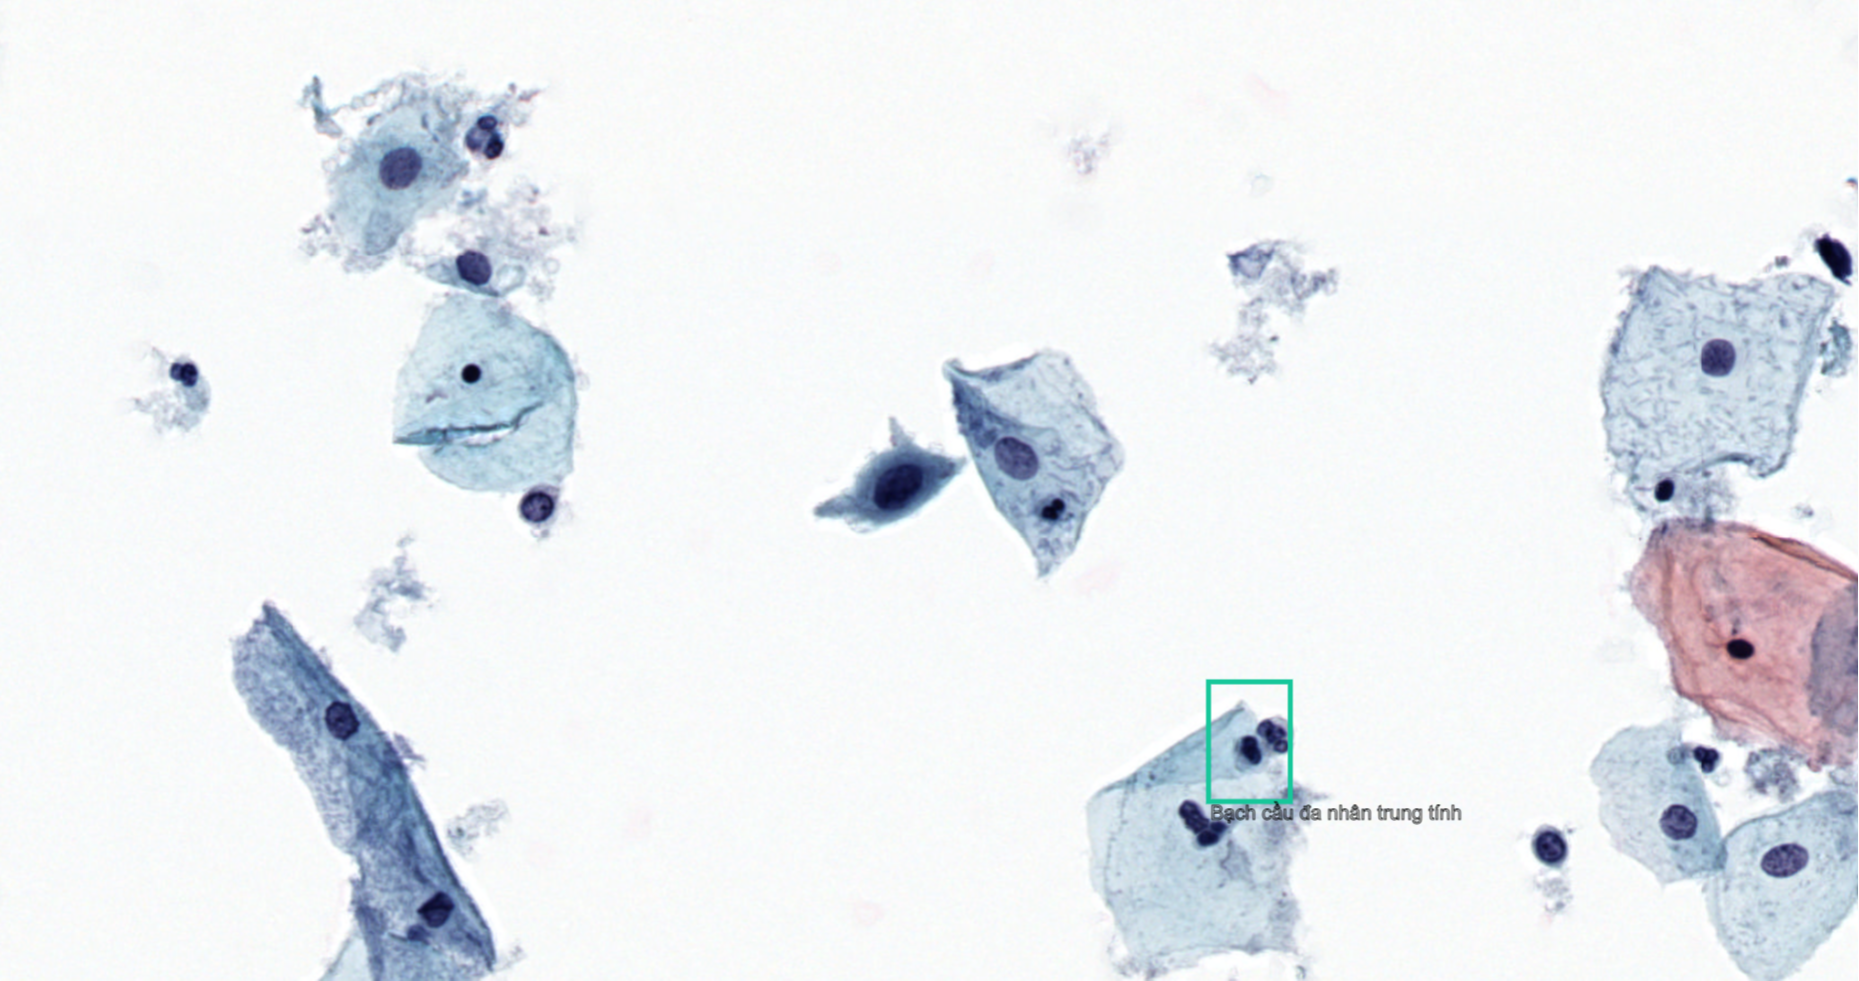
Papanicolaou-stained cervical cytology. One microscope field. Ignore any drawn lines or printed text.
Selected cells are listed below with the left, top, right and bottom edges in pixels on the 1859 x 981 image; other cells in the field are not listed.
- left=763, top=284, right=1184, bottom=643: squamous metaplasia